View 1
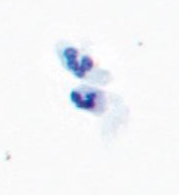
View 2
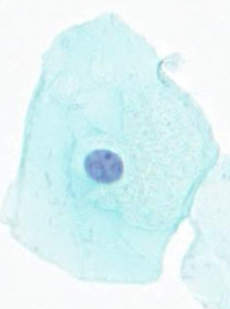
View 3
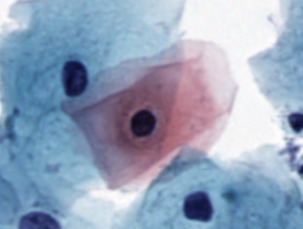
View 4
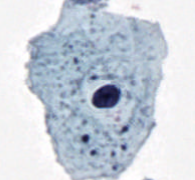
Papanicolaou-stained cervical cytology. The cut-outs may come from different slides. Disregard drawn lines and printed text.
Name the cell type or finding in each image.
View 1: polymorphonuclear neutrophil(s)
View 2: intermediate squamous cell(s)
View 3: superficial squamous cell(s)
View 4: intermediate squamous cell(s)